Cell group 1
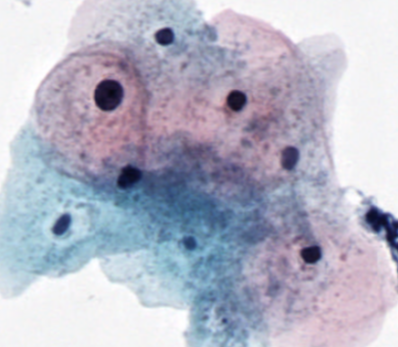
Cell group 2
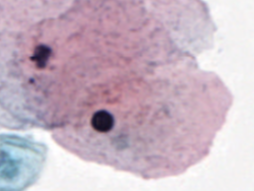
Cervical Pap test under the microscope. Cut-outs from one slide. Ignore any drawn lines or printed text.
{"cell_group_1": "superficial squamous cell(s)", "cell_group_2": "superficial squamous cell(s)"}